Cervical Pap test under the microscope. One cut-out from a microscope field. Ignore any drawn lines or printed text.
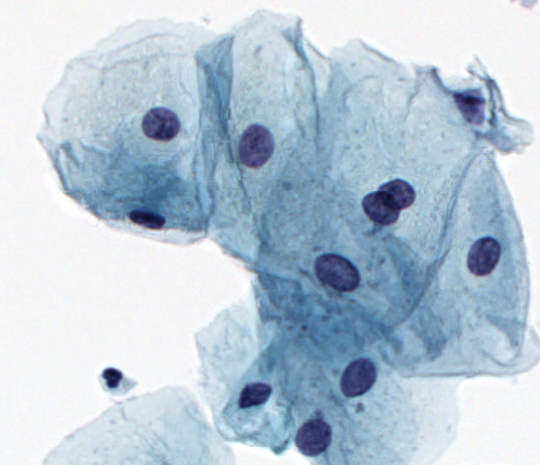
Finding: intermediate squamous cell(s)
Category: normal cellular component